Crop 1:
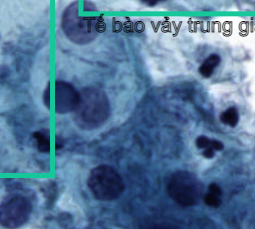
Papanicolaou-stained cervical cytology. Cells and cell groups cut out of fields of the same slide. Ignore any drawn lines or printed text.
{"finding": "intermediate squamous cell(s)", "category": "normal cellular component"}
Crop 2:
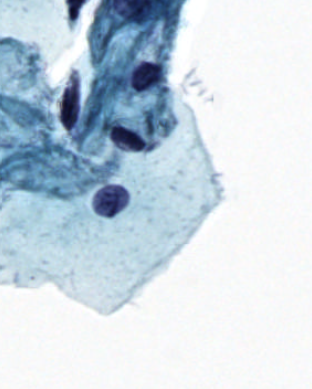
{"finding": "intermediate squamous cell(s)", "category": "normal cellular component"}
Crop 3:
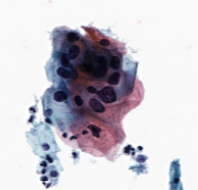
{"finding": "LSIL", "category": "epithelial cell abnormality, squamous"}